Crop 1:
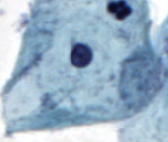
Papanicolaou-stained cervical cytology.
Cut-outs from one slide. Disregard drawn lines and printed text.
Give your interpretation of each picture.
This shows superficial squamous cell(s).
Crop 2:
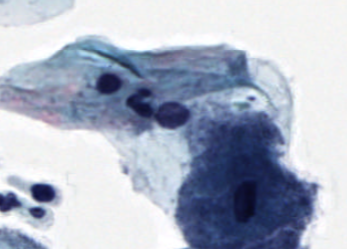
The finding here is intermediate squamous cell(s).